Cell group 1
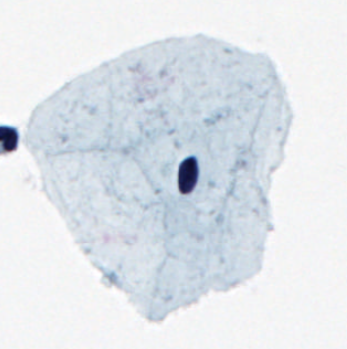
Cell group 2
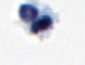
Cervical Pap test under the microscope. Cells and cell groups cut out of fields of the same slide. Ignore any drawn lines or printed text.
Cell group 1: superficial squamous cell(s)
Cell group 2: polymorphonuclear neutrophil(s)